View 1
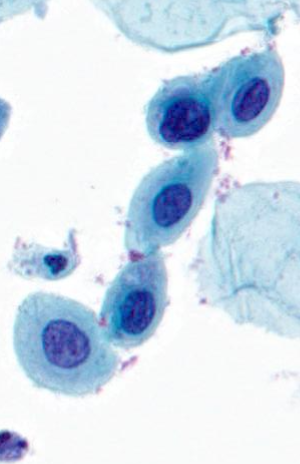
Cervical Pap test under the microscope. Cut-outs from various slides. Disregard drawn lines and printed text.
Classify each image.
Interpretation: atypical squamous cells, cannot exclude HSIL (ASC-H).
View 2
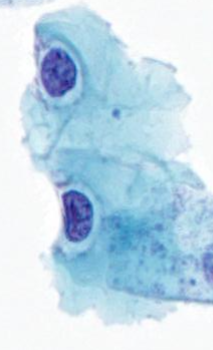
Interpretation: atypical squamous cells of undetermined significance (ASC-US).
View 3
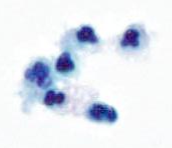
The finding here is neutrophil(s).
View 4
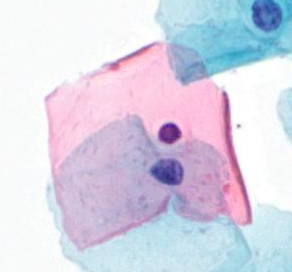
Superficial squamous cell(s).